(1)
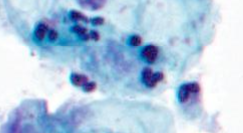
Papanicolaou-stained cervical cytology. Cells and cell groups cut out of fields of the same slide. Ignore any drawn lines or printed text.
Finding: neutrophil(s)
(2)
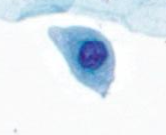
Finding: squamous metaplasia
Category: non-neoplastic finding
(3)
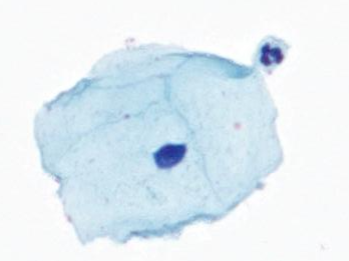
Finding: intermediate squamous cell(s)
Category: normal cellular component